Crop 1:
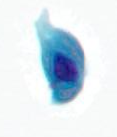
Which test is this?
Cervical Pap test under the microscope.
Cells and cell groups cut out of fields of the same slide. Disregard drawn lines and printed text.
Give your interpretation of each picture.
Interpretation: squamous metaplasia.
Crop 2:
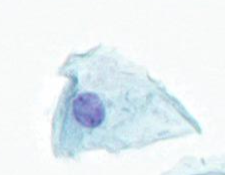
The finding here is intermediate squamous cell(s).
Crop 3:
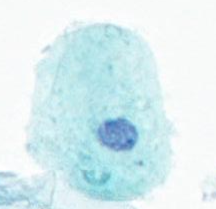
Seen here: intermediate squamous cell(s) (category: normal cellular component).
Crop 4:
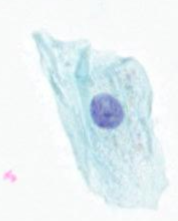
This shows intermediate squamous cell(s).
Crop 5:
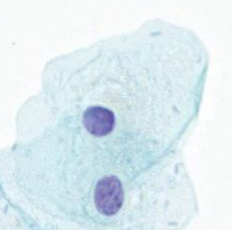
Read as intermediate squamous cell(s).